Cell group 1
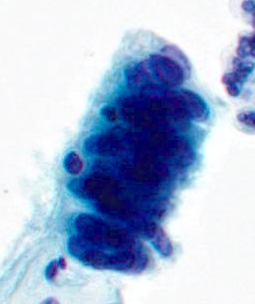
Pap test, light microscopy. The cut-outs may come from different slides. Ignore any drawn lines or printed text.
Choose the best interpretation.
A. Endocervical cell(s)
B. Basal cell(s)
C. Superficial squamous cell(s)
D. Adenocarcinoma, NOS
A. Endocervical cell(s)
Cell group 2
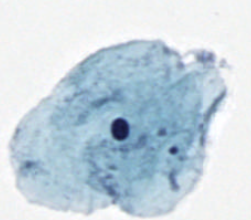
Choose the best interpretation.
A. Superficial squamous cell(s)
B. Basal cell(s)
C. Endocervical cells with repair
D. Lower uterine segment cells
A. Superficial squamous cell(s)
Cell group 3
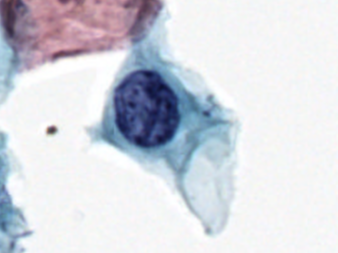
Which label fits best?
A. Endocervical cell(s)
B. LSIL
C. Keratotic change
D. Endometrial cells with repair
B. LSIL